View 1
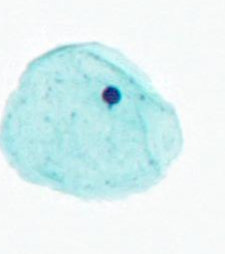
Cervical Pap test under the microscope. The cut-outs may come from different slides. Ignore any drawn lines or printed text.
{"finding": "superficial squamous cell(s)", "category": "normal cellular component"}
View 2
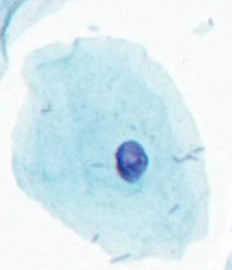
{"finding": "superficial squamous cell(s)", "category": "normal cellular component"}
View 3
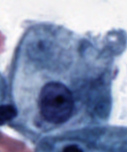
{"finding": "ASC-US", "category": "epithelial cell abnormality, squamous"}